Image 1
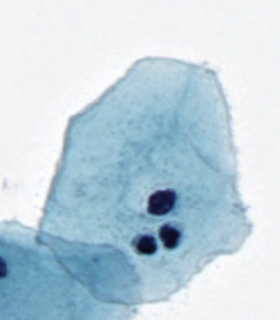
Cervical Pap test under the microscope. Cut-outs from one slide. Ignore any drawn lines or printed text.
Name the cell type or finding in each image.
Interpretation: intermediate squamous cell(s).
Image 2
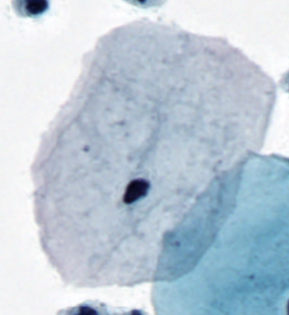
Superficial squamous cell(s). Category: normal cellular component.
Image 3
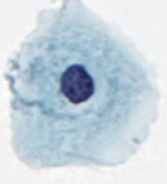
The finding here is intermediate squamous cell(s).
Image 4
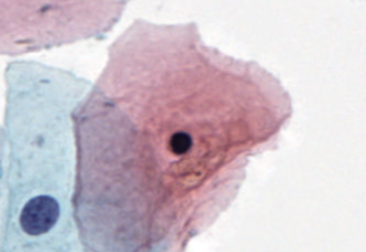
This shows superficial squamous cell(s).
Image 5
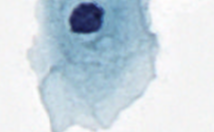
Intermediate squamous cell(s).